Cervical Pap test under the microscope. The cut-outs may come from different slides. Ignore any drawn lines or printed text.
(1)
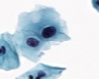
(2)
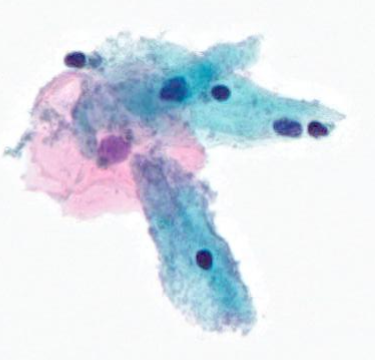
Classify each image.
Image 1: ASC-US
Image 2: intermediate squamous cell(s)